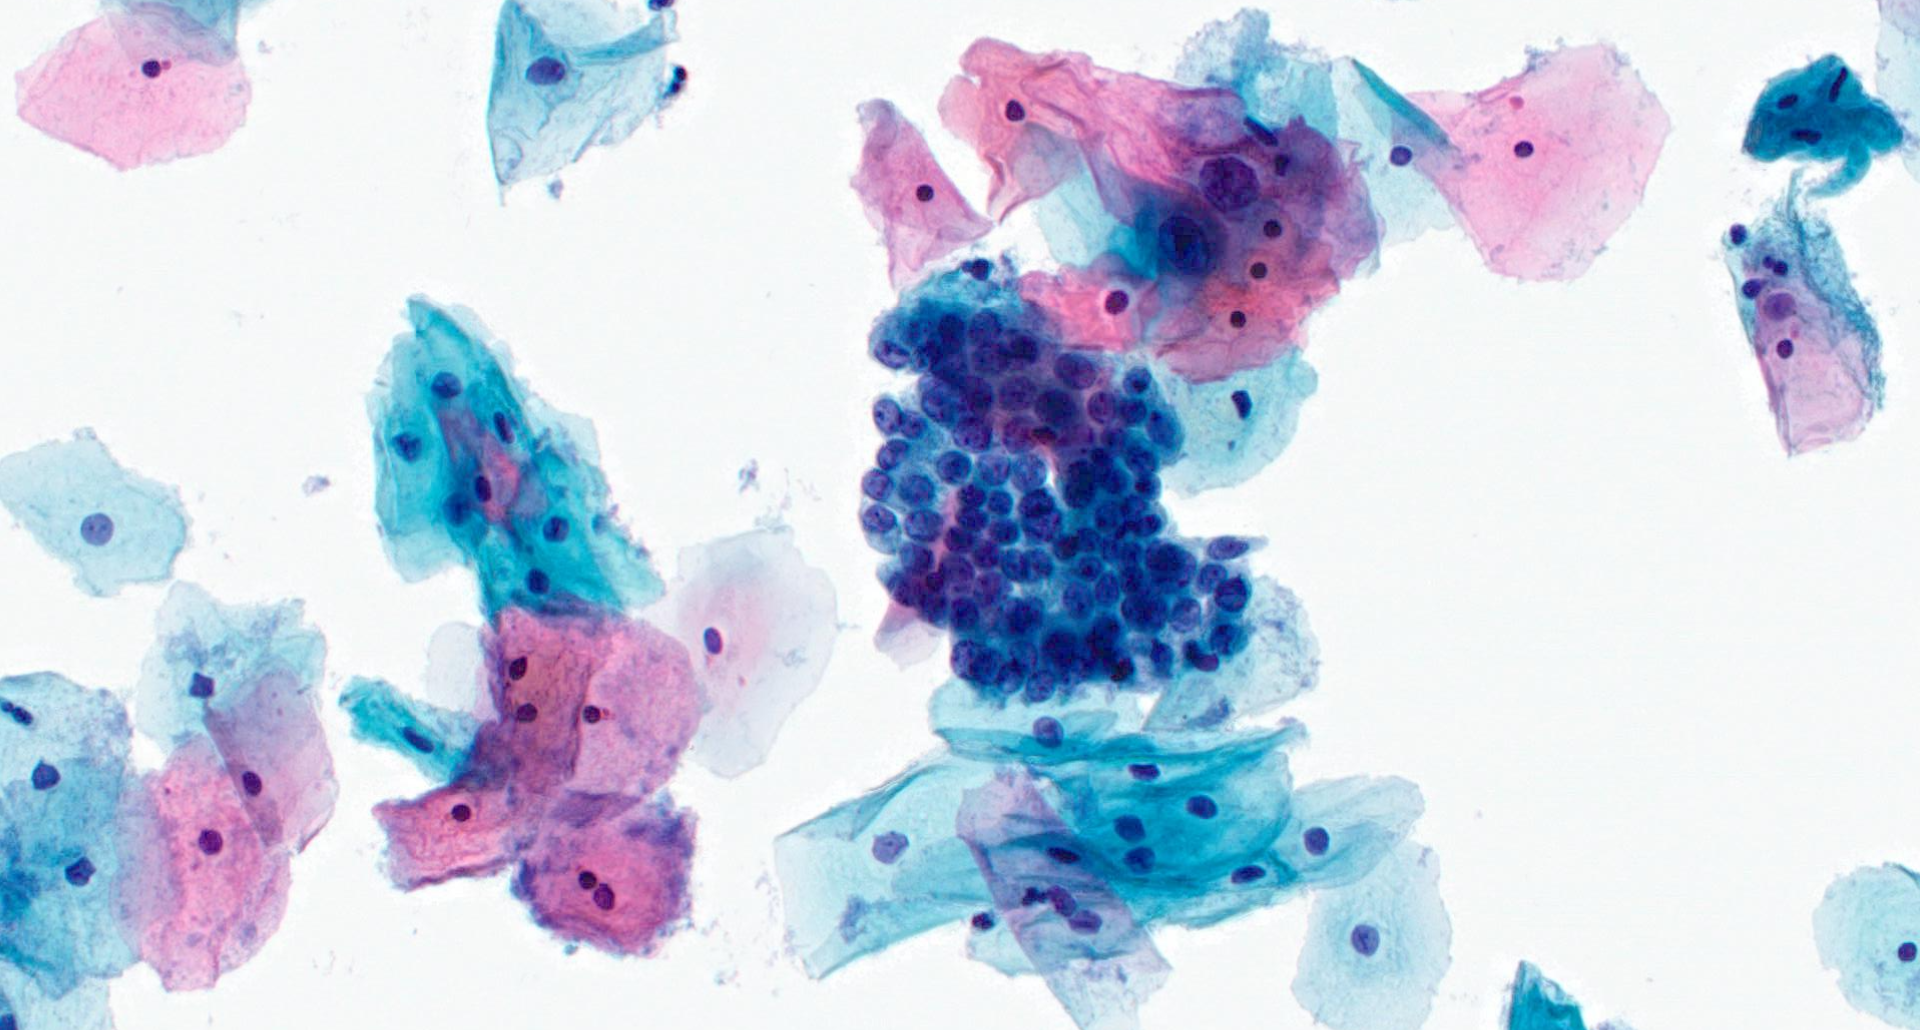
Papanicolaou-stained cervical cytology.
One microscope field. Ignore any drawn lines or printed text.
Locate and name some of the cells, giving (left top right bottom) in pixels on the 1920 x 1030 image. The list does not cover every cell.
1. Intermediate squamous cell(s): (311 257 692 631)
2. Intermediate squamous cell(s): (480 0 686 191)
3. Intermediate squamous cell(s): (744 751 1058 981)
4. Endocervical glandular cell(s): (819 248 1306 717)
5. Low-grade squamous intraepithelial lesion (LSIL): (1008 42 1396 302)
6. Superficial squamous cell(s): (1712 184 1906 469)